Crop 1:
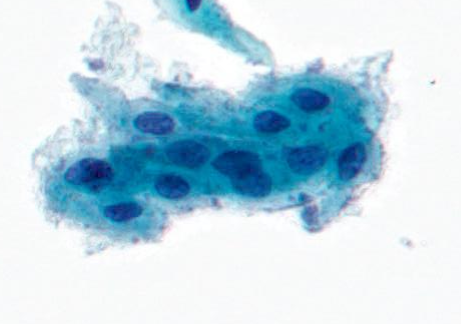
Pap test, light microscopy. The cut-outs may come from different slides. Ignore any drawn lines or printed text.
Squamous metaplasia.
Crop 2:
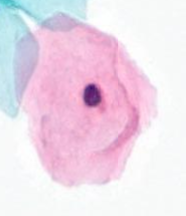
Seen here: superficial squamous cell(s) (category: normal cellular component).
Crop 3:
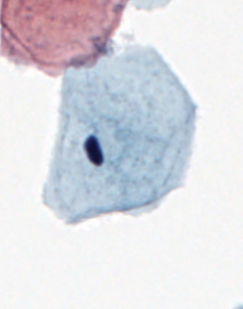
Superficial squamous cell(s).
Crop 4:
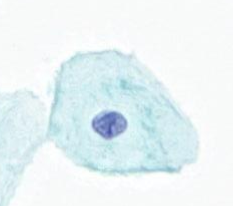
This shows intermediate squamous cell(s).
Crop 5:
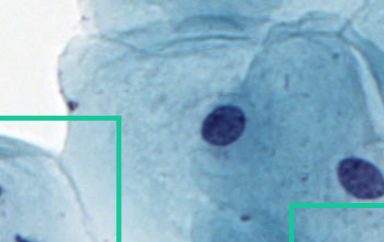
Read as intermediate squamous cell(s).
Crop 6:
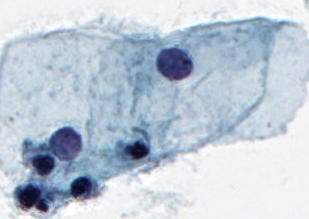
The finding here is intermediate squamous cell(s).